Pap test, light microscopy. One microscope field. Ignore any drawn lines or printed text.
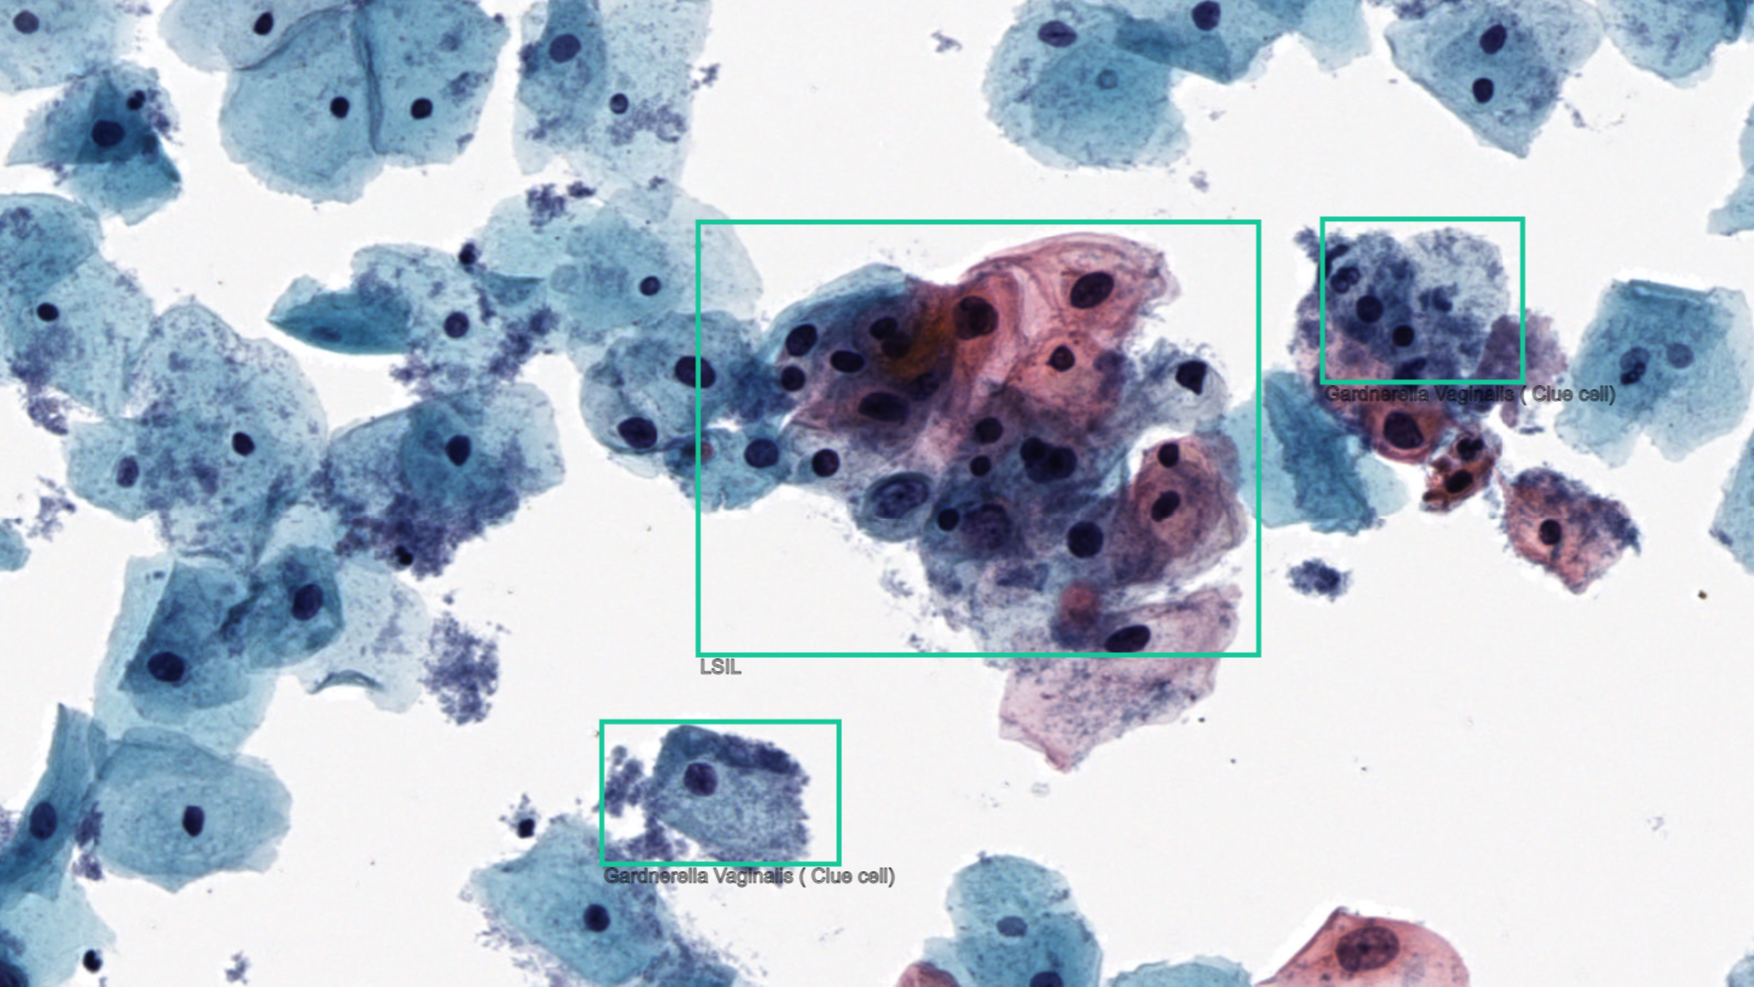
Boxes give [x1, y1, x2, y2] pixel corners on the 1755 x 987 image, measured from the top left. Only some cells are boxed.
1. Gardnerella vaginalis (shift in flora suggestive of bacterial vaginosis): [67, 328, 261, 537]
2. Gardnerella vaginalis (shift in flora suggestive of bacterial vaginosis): [319, 384, 558, 575]
3. Gardnerella vaginalis (shift in flora suggestive of bacterial vaginosis): [602, 722, 840, 865]
4. Gardnerella vaginalis (shift in flora suggestive of bacterial vaginosis): [1323, 220, 1523, 383]